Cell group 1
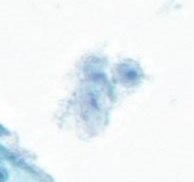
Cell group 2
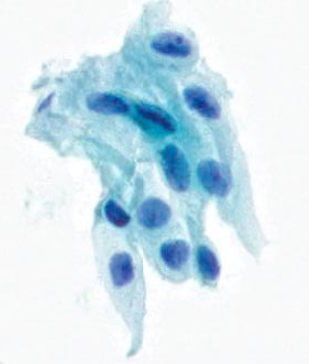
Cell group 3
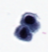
Papanicolaou-stained cervical cytology.
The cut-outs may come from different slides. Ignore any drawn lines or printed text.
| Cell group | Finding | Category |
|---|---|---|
| 1 | Trichomonas vaginalis | organism |
| 2 | squamous metaplasia | non-neoplastic finding |
| 3 | HSIL | epithelial cell abnormality, squamous |